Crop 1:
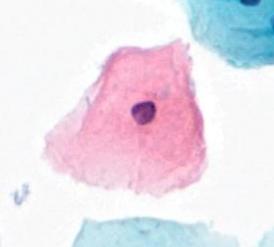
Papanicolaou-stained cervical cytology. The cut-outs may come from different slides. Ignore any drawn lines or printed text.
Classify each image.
Read as superficial squamous cell(s).
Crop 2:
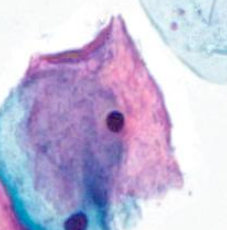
Interpretation: superficial squamous cell(s).